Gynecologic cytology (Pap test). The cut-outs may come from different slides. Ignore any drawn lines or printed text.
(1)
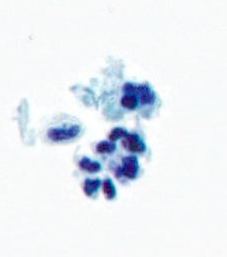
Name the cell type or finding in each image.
Neutrophil(s).
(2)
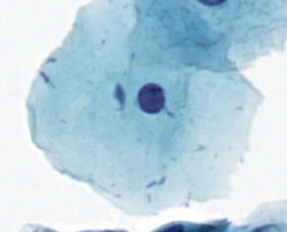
Interpretation: superficial squamous cell(s).